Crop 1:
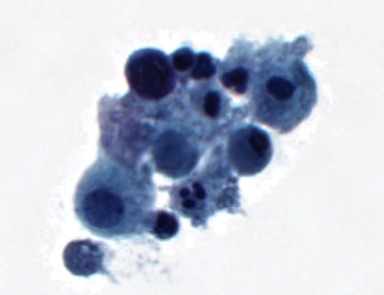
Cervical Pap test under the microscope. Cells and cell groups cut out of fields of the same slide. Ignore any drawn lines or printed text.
This shows parabasal cell(s).
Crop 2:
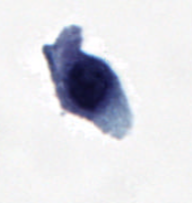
Read as parabasal cell(s).